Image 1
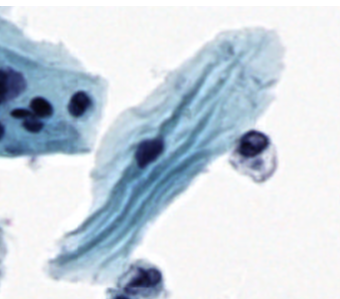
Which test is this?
Cervical Pap test under the microscope.
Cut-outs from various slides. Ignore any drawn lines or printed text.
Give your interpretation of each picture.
Interpretation: superficial squamous cell(s).
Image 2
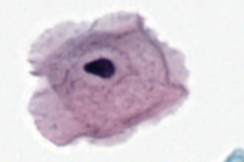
The finding here is superficial squamous cell(s).
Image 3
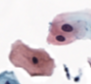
Seen here: superficial squamous cell(s) (category: normal cellular component).
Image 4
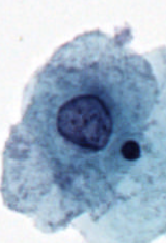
Read as ASC-H.